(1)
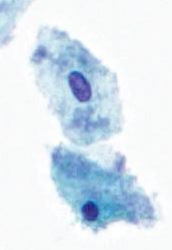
Gynecologic cytology (Pap test).
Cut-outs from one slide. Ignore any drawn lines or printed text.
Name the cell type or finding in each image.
This shows Gardnerella vaginalis.
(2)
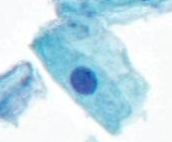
Gardnerella vaginalis. Category: organism.
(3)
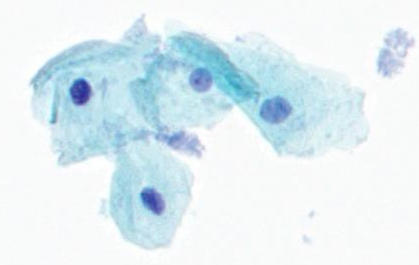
Seen here: intermediate squamous cell(s) (category: normal cellular component).
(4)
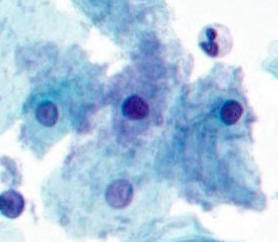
Gardnerella vaginalis. Category: organism.
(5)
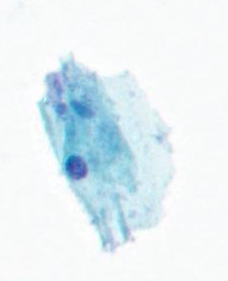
Read as superficial squamous cell(s).